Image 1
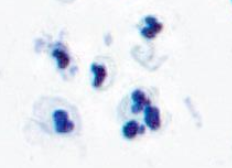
Papanicolaou-stained cervical cytology.
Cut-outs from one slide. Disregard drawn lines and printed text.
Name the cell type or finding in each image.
Read as polymorphonuclear neutrophil(s).
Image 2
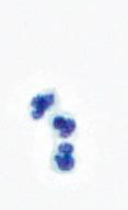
The finding here is polymorphonuclear neutrophil(s).
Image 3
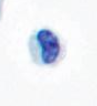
Interpretation: histiocyte(s).
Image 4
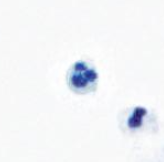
Polymorphonuclear neutrophil(s).